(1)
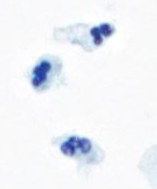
Cervical cytology, Papanicolaou stain.
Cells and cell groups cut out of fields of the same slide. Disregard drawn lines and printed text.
This shows neutrophil(s).
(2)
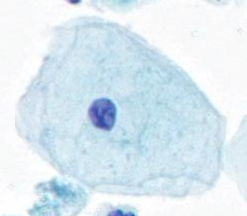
Intermediate squamous cell(s). Category: normal cellular component.
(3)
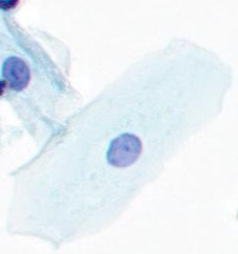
Interpretation: intermediate squamous cell(s).
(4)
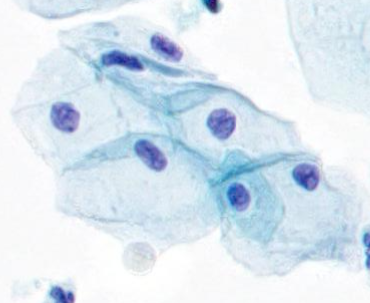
The finding here is intermediate squamous cell(s).
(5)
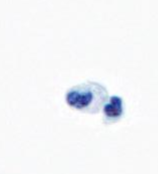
Interpretation: neutrophil(s).